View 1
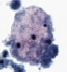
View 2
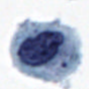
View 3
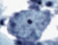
Cervical cytology, Papanicolaou stain.
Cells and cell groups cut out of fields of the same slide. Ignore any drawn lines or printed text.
View 1: Gardnerella vaginalis (shift in flora suggestive of bacterial vaginosis)
View 2: high-grade squamous intraepithelial lesion (HSIL)
View 3: Gardnerella vaginalis (shift in flora suggestive of bacterial vaginosis)